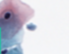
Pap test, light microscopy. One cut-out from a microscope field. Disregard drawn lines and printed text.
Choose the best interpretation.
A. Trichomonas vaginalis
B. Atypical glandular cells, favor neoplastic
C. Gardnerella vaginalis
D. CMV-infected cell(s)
A. Trichomonas vaginalis